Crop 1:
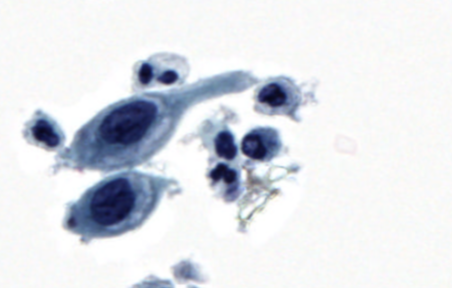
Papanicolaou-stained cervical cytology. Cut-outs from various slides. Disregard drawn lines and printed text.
Seen here: atypical squamous cells, cannot exclude HSIL (ASC-H) (category: epithelial cell abnormality, squamous).
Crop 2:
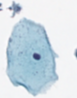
The finding here is intermediate squamous cell(s).
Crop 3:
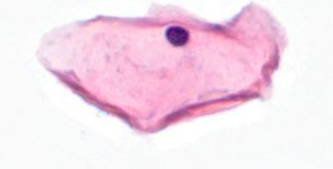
Read as superficial squamous cell(s).